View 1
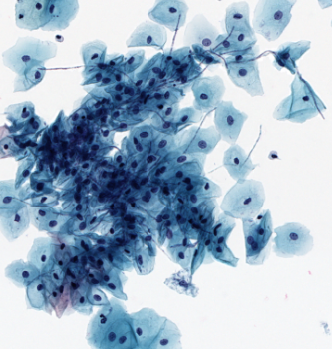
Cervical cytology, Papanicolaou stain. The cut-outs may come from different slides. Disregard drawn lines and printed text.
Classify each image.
The finding here is Candida spp.
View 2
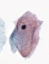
Superficial squamous cell(s). Category: normal cellular component.
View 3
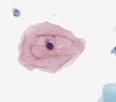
Superficial squamous cell(s). Category: normal cellular component.
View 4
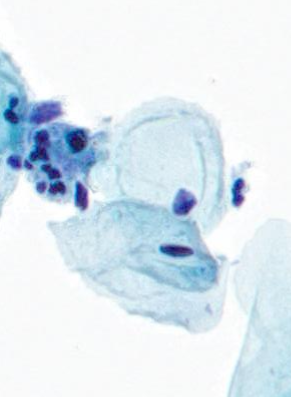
Superficial squamous cell(s).
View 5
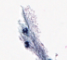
Read as polymorphonuclear neutrophil(s).
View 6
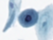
Squamous metaplasia.
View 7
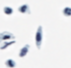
Interpretation: endocervical glandular cell(s).
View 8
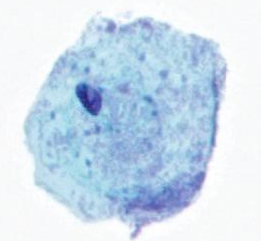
The finding here is Gardnerella vaginalis (shift in flora suggestive of bacterial vaginosis).